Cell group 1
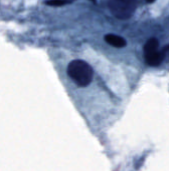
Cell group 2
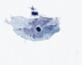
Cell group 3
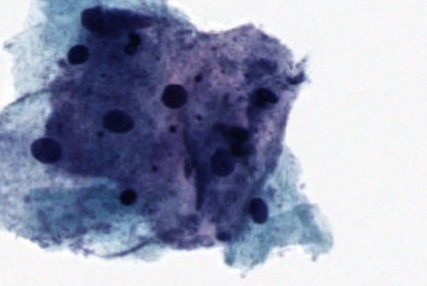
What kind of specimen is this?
Cervical cytology, Papanicolaou stain.
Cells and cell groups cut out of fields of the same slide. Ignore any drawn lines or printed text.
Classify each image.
Cell group 1: intermediate squamous cell(s)
Cell group 2: Gardnerella vaginalis (shift in flora suggestive of bacterial vaginosis)
Cell group 3: Gardnerella vaginalis (shift in flora suggestive of bacterial vaginosis)